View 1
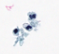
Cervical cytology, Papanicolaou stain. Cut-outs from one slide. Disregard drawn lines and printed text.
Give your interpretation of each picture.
Read as polymorphonuclear neutrophil(s).
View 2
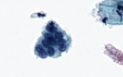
Seen here: endocervical cell(s) (category: normal cellular component).
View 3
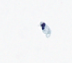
Interpretation: polymorphonuclear neutrophil(s).
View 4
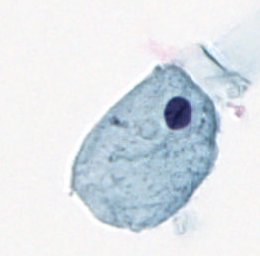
The finding here is intermediate squamous cell(s).
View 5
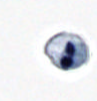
Read as polymorphonuclear neutrophil(s).
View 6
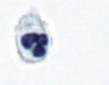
The finding here is polymorphonuclear neutrophil(s).